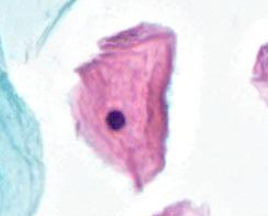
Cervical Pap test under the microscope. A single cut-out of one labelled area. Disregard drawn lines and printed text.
Interpretation: superficial squamous cell(s).